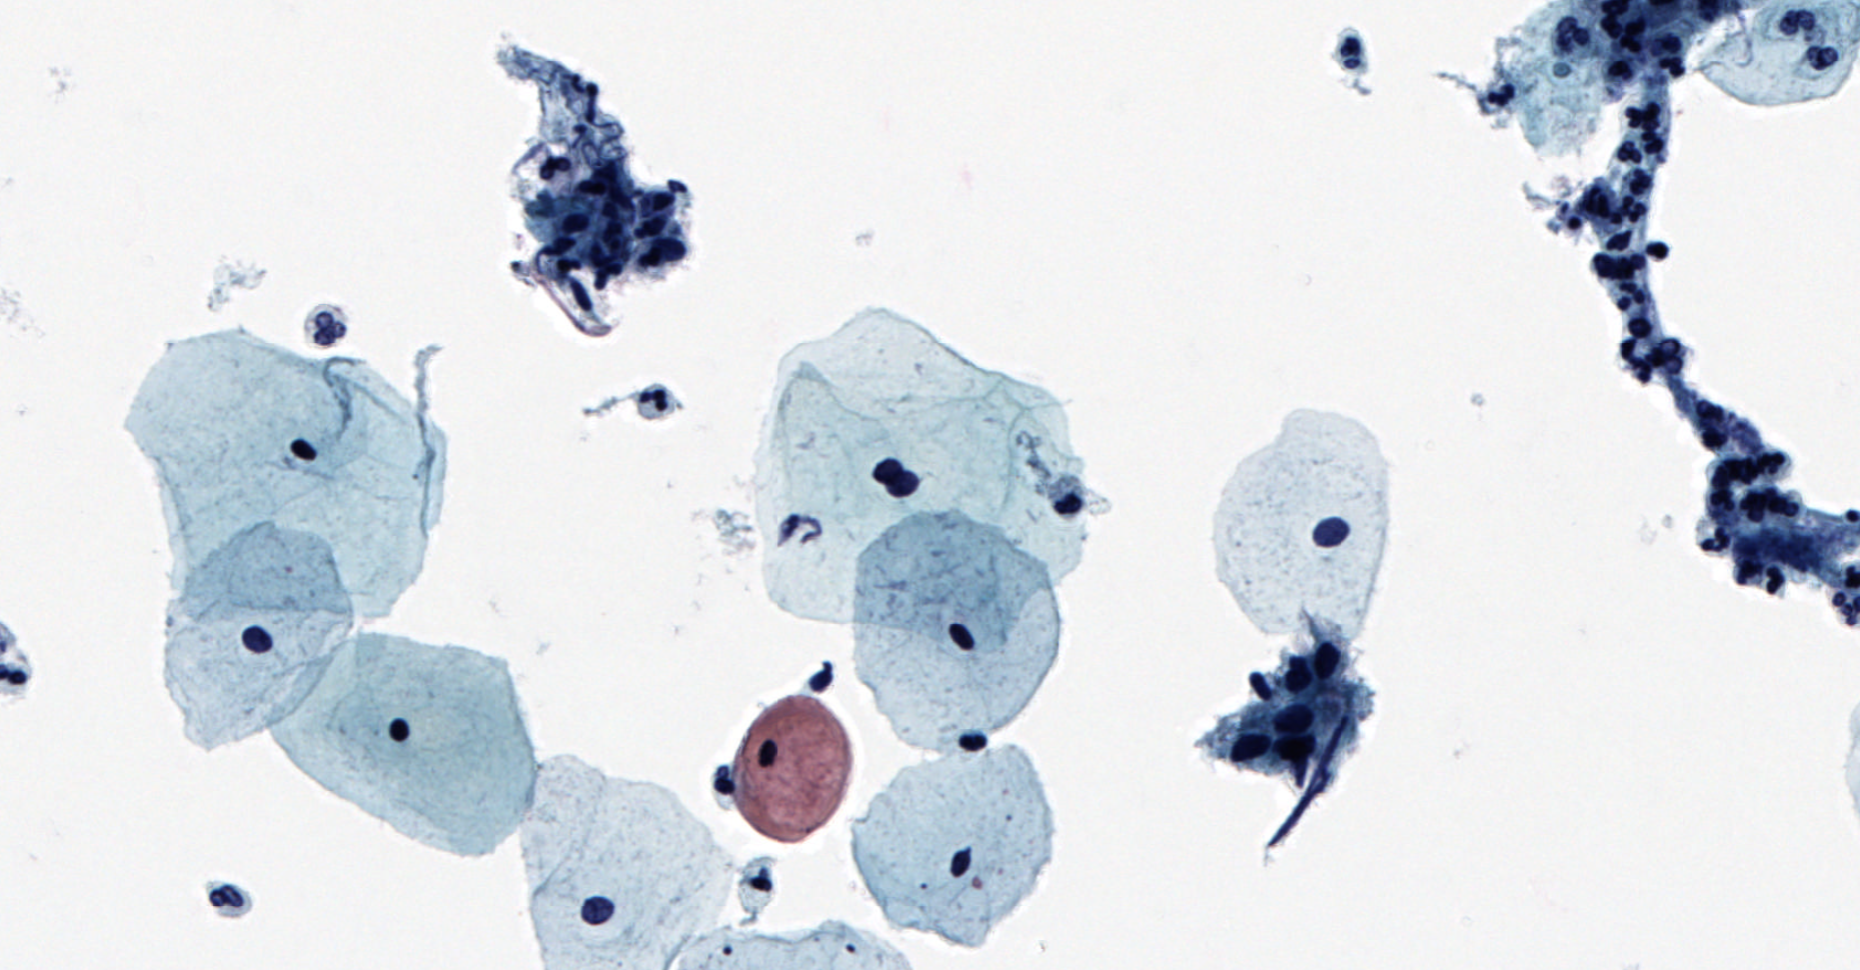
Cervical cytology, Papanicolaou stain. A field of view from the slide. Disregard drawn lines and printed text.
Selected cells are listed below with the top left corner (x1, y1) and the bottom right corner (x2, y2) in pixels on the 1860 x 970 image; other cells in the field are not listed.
1. Superficial squamous cell(s): x1=120, y1=318, x2=551, y2=847
2. Polymorphonuclear neutrophil(s): x1=207, y1=882, x2=284, y2=930
3. Polymorphonuclear neutrophil(s): x1=485, y1=66, x2=771, y2=305
4. Superficial squamous cell(s): x1=719, y1=506, x2=1130, y2=943
5. Intermediate squamous cell(s): x1=1217, y1=410, x2=1440, y2=652
6. Polymorphonuclear neutrophil(s): x1=1322, y1=12, x2=1399, y2=93
7. Polymorphonuclear neutrophil(s): x1=1466, y1=3, x2=1860, y2=595